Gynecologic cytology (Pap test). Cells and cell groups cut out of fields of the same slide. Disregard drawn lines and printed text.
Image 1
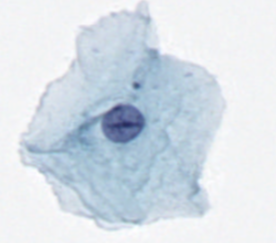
Read as intermediate squamous cell(s).
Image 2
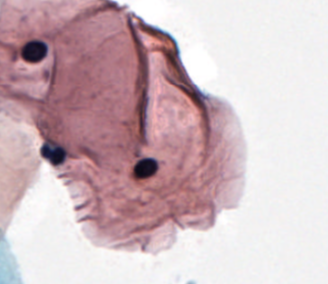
Superficial squamous cell(s).
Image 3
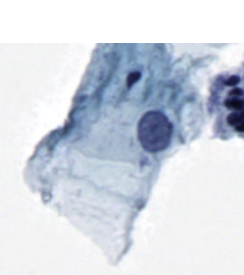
Seen here: intermediate squamous cell(s) (category: normal cellular component).
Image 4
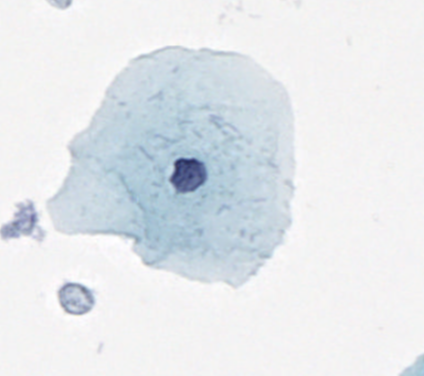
Seen here: intermediate squamous cell(s) (category: normal cellular component).
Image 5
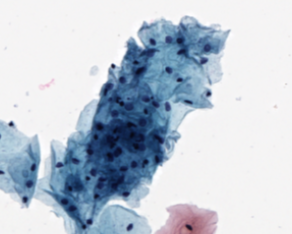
Seen here: intermediate squamous cell(s) (category: normal cellular component).